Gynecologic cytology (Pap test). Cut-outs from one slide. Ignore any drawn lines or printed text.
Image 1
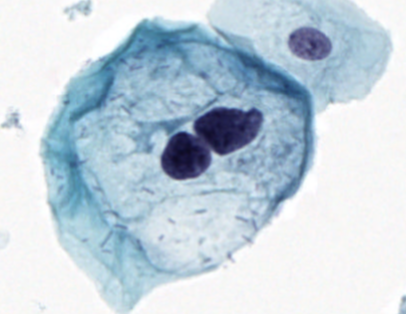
{"finding": "LSIL", "category": "epithelial cell abnormality, squamous"}
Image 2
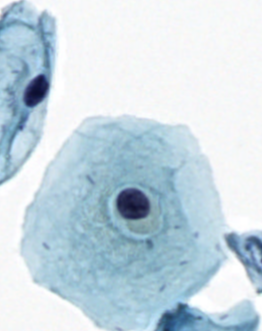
{"finding": "intermediate squamous cell(s)", "category": "normal cellular component"}
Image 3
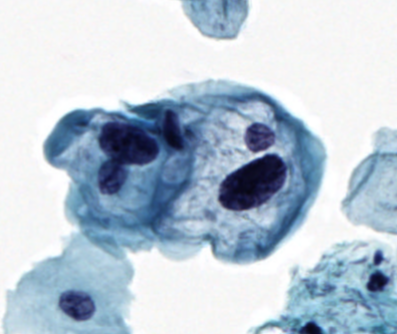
{"finding": "LSIL", "category": "epithelial cell abnormality, squamous"}
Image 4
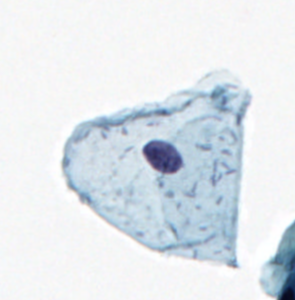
{"finding": "intermediate squamous cell(s)", "category": "normal cellular component"}
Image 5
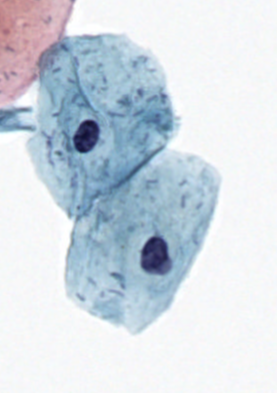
{"finding": "intermediate squamous cell(s)", "category": "normal cellular component"}
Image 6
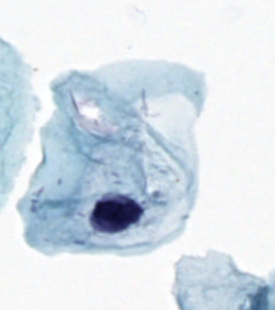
{"finding": "ASC-US", "category": "epithelial cell abnormality, squamous"}
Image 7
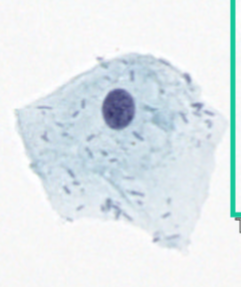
{"finding": "intermediate squamous cell(s)", "category": "normal cellular component"}
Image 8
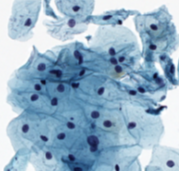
{"finding": "intermediate squamous cell(s)", "category": "normal cellular component"}